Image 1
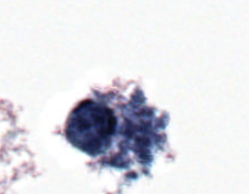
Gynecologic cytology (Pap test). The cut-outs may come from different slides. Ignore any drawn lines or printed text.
Finding: atypical glandular cells, not otherwise specified (AGC-NOS)
Category: epithelial cell abnormality, glandular
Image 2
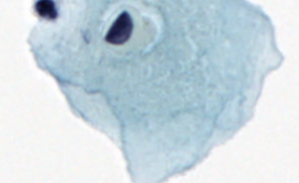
Finding: intermediate squamous cell(s)
Category: normal cellular component
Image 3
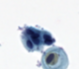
Finding: ASC-H
Category: epithelial cell abnormality, squamous
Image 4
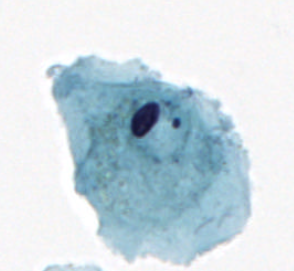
Finding: intermediate squamous cell(s)
Category: normal cellular component
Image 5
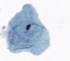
Finding: superficial squamous cell(s)
Category: normal cellular component